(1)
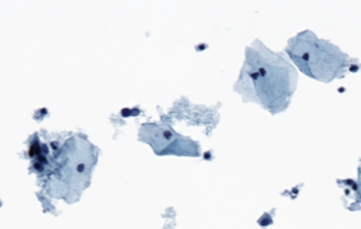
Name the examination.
Gynecologic cytology (Pap test).
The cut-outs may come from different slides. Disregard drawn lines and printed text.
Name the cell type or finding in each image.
Read as superficial squamous cell(s).
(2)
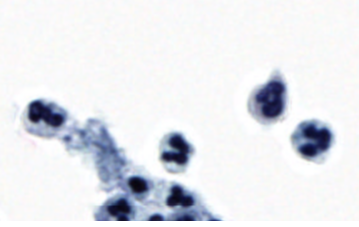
Neutrophil(s).
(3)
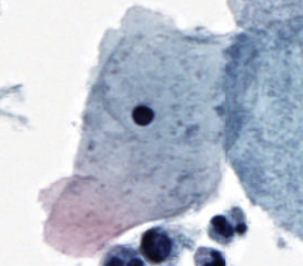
Seen here: superficial squamous cell(s) (category: normal cellular component).
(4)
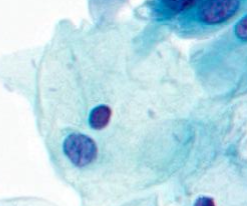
The finding here is atypical squamous cells of undetermined significance (ASC-US).
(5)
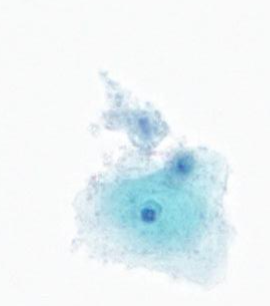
Read as Trichomonas vaginalis.
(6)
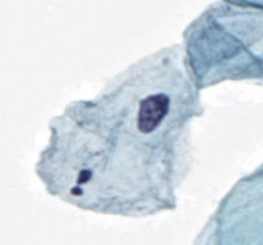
Intermediate squamous cell(s). Category: normal cellular component.